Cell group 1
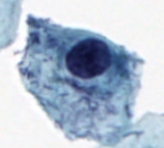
Gynecologic cytology (Pap test).
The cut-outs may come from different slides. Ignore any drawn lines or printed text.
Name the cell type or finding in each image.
Parabasal cell(s).
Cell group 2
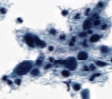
Read as ASC-H.
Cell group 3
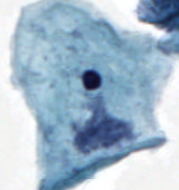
The finding here is superficial squamous cell(s).
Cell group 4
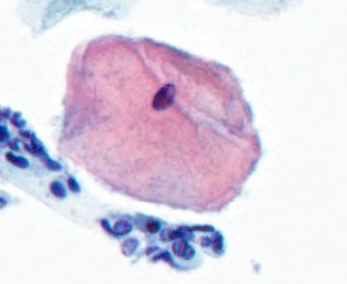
The finding here is superficial squamous cell(s).
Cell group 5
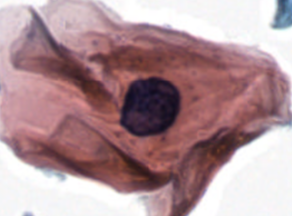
Atypical squamous cells of undetermined significance (ASC-US). Category: epithelial cell abnormality, squamous.